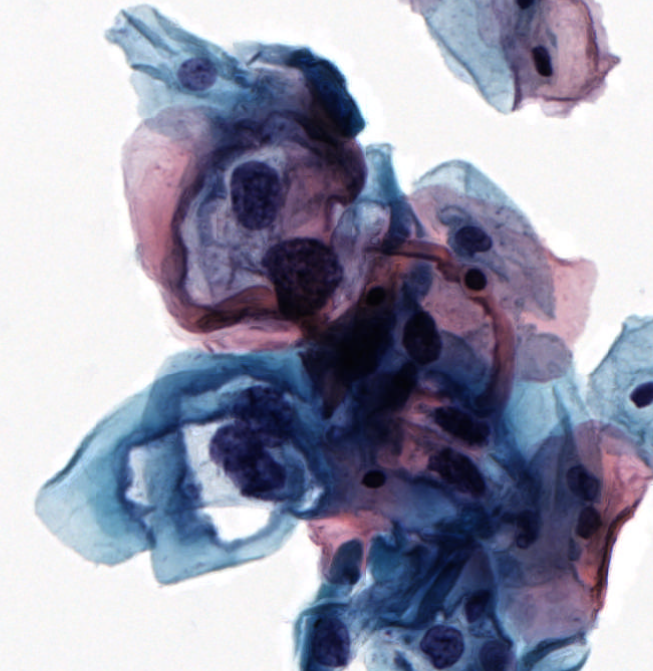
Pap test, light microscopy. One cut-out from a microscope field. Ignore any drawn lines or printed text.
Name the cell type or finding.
The finding here is low-grade squamous intraepithelial lesion (LSIL).